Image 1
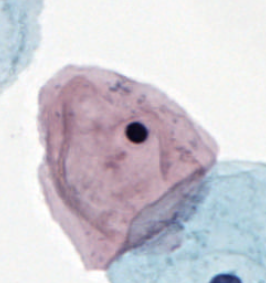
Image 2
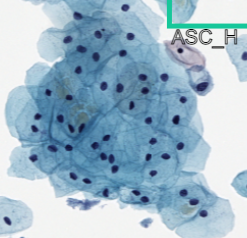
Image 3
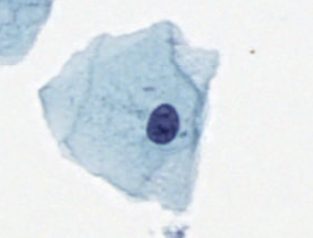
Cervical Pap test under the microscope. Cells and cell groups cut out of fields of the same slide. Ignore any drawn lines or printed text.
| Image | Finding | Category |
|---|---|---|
| 1 | superficial squamous cell(s) | normal cellular component |
| 2 | intermediate squamous cell(s) | normal cellular component |
| 3 | intermediate squamous cell(s) | normal cellular component |